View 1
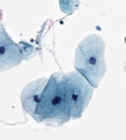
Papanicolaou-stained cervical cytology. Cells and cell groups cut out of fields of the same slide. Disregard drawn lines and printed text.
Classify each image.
Candida spp.
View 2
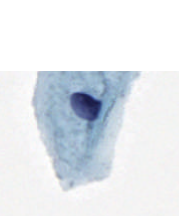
Seen here: intermediate squamous cell(s) (category: normal cellular component).
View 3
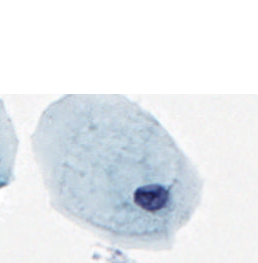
Intermediate squamous cell(s). Category: normal cellular component.
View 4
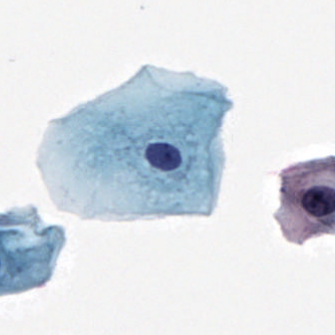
Intermediate squamous cell(s). Category: normal cellular component.
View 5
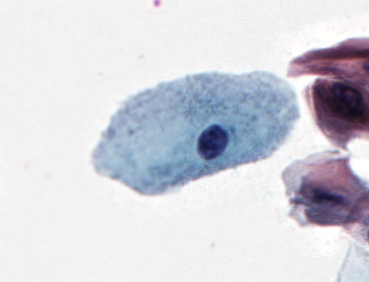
Interpretation: intermediate squamous cell(s).
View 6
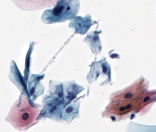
Seen here: Candida spp. (category: organism).